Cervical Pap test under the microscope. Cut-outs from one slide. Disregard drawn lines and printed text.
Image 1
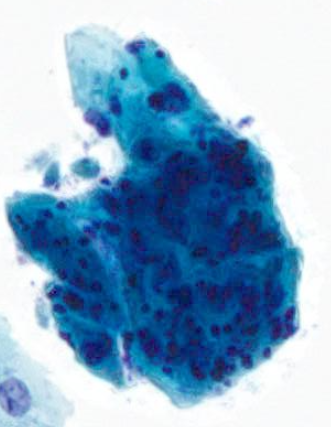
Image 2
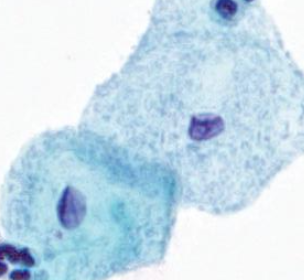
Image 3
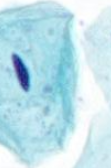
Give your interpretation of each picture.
Image 1: squamous cell(s) with repair
Image 2: Gardnerella vaginalis
Image 3: superficial squamous cell(s)